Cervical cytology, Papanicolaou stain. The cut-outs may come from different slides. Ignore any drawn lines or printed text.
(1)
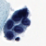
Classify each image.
Read as low-grade squamous intraepithelial lesion (LSIL).
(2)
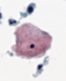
The finding here is superficial squamous cell(s).
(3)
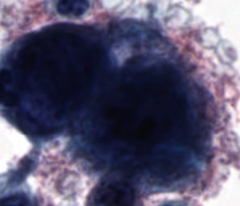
Read as cell(s) infected with herpes simplex virus (HSV).
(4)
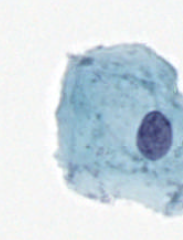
Read as intermediate squamous cell(s).